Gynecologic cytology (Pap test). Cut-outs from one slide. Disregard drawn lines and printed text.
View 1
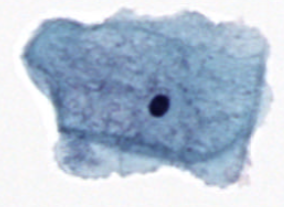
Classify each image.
Seen here: superficial squamous cell(s) (category: normal cellular component).
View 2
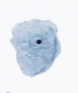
The finding here is superficial squamous cell(s).
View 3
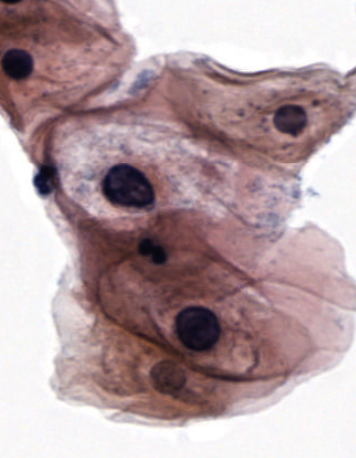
This shows ASC-US.
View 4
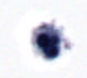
Polymorphonuclear neutrophil(s).